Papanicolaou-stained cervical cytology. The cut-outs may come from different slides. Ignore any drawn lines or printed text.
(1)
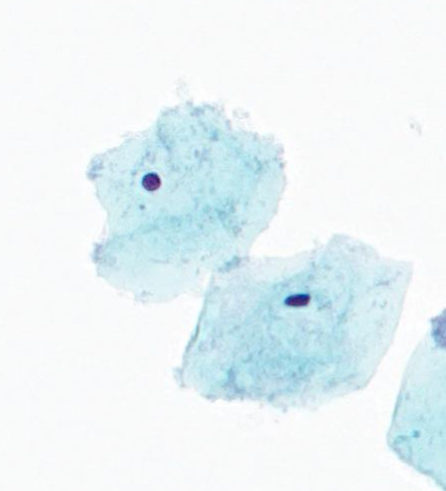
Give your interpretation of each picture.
Seen here: superficial squamous cell(s) (category: normal cellular component).
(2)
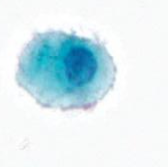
This shows squamous metaplasia.
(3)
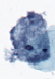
Gardnerella vaginalis. Category: organism.
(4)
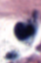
Lymphocyte(s).